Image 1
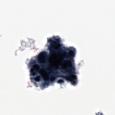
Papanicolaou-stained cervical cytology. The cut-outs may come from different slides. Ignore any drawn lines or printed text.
High-grade squamous intraepithelial lesion (HSIL).
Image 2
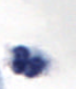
The finding here is polymorphonuclear neutrophil(s).